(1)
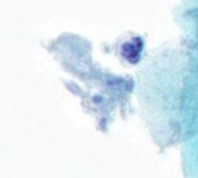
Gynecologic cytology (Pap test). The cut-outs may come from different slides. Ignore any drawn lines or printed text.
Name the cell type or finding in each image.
This shows Trichomonas vaginalis.
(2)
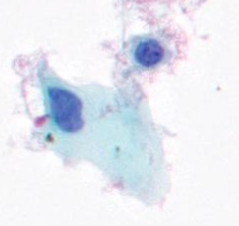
Seen here: ASC-H (category: epithelial cell abnormality, squamous).
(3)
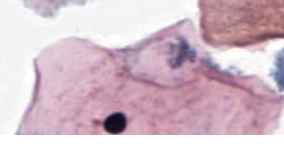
Interpretation: superficial squamous cell(s).
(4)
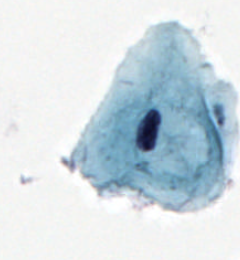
Intermediate squamous cell(s). Category: normal cellular component.